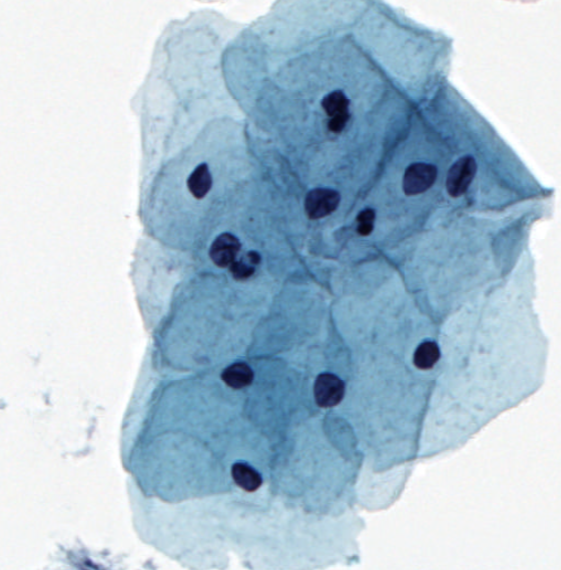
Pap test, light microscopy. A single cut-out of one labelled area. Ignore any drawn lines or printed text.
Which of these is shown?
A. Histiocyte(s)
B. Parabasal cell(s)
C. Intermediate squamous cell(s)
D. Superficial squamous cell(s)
C. Intermediate squamous cell(s)